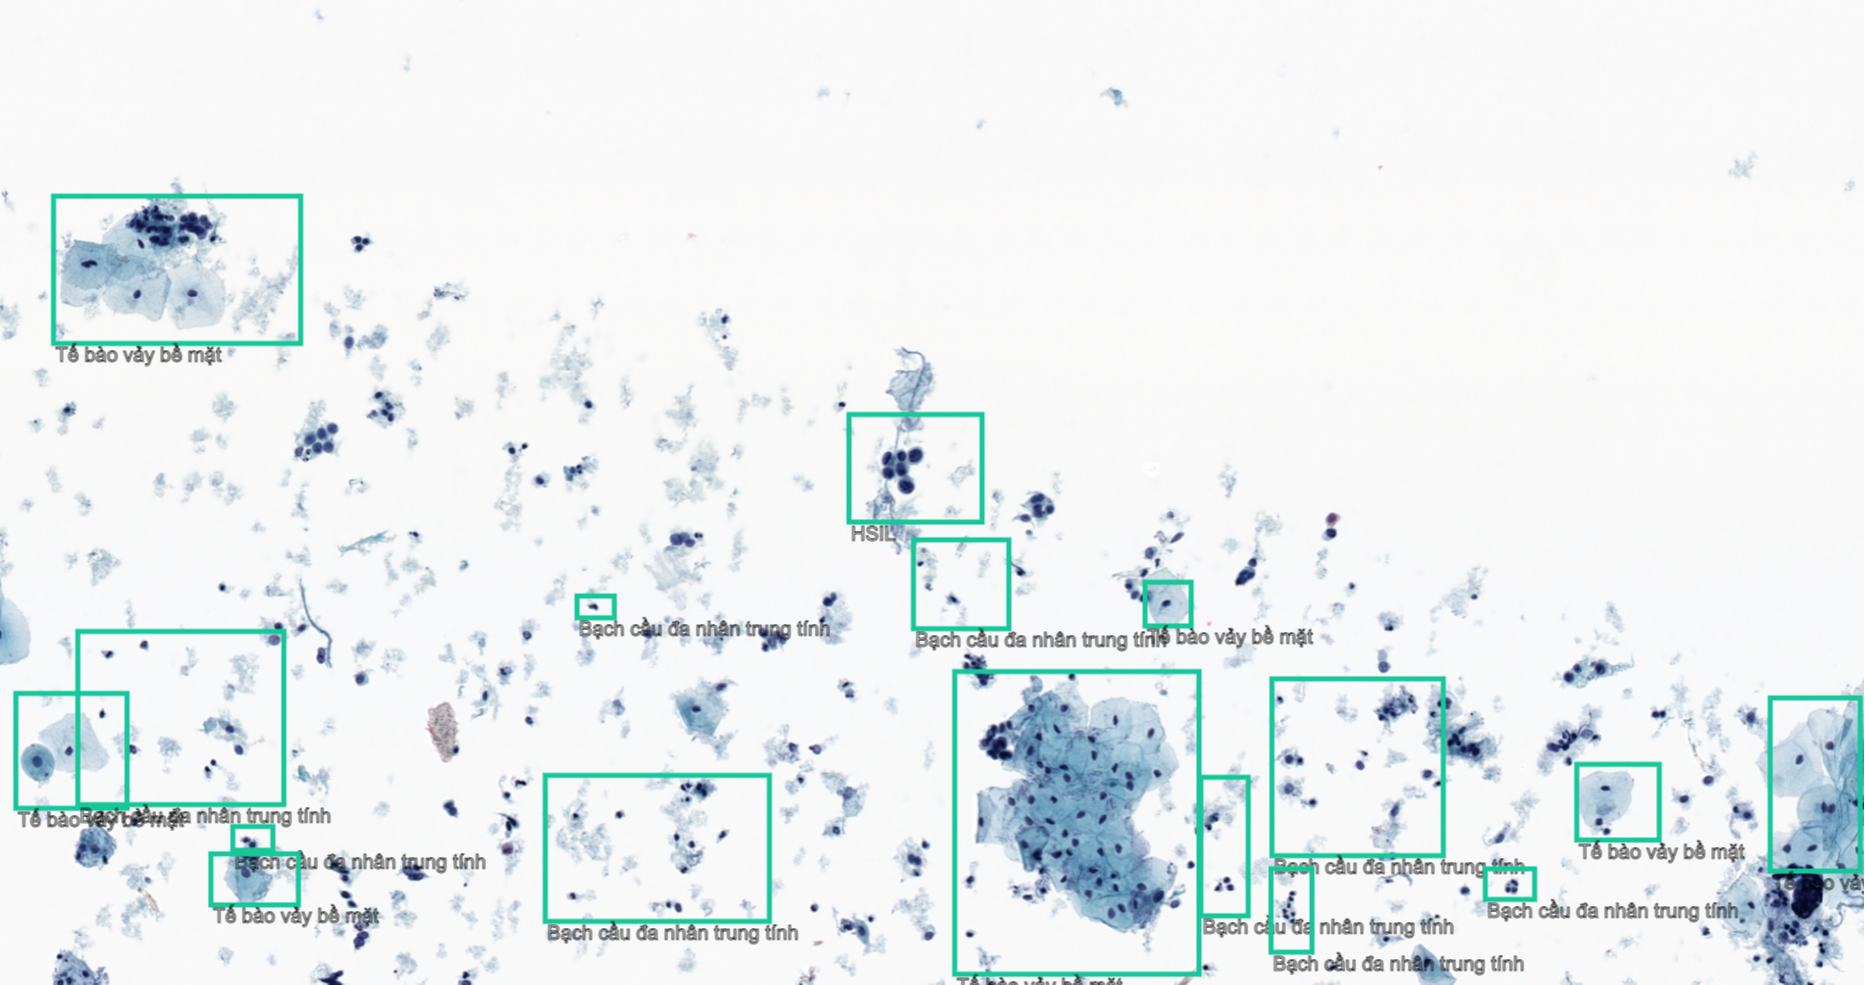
Cervical cytology, Papanicolaou stain.
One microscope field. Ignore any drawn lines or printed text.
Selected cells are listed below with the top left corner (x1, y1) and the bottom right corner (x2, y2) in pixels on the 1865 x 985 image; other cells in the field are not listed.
1. Superficial squamous cell(s): x1=54, y1=197, x2=301, y2=344
2. Neutrophil(s): x1=78, y1=632, x2=284, y2=805
3. Superficial squamous cell(s): x1=211, y1=854, x2=299, y2=905
4. Neutrophil(s): x1=466, y1=610, x2=549, y2=734
5. Neutrophil(s): x1=488, y1=393, x2=621, y2=512
6. Neutrophil(s): x1=546, y1=776, x2=770, y2=922
7. Superficial squamous cell(s): x1=672, y1=671, x2=750, y2=758
8. Neutrophil(s): x1=914, y1=540, x2=1009, y2=629
9. Superficial squamous cell(s): x1=1146, y1=583, x2=1192, y2=626
10. Neutrophil(s): x1=1201, y1=778, x2=1249, y2=916
11. Neutrophil(s): x1=1272, y1=869, x2=1313, y2=953
12. Neutrophil(s): x1=1272, y1=679, x2=1444, y2=856
13. Superficial squamous cell(s): x1=1577, y1=765, x2=1660, y2=841
14. Superficial squamous cell(s): x1=1771, y1=698, x2=1861, y2=872